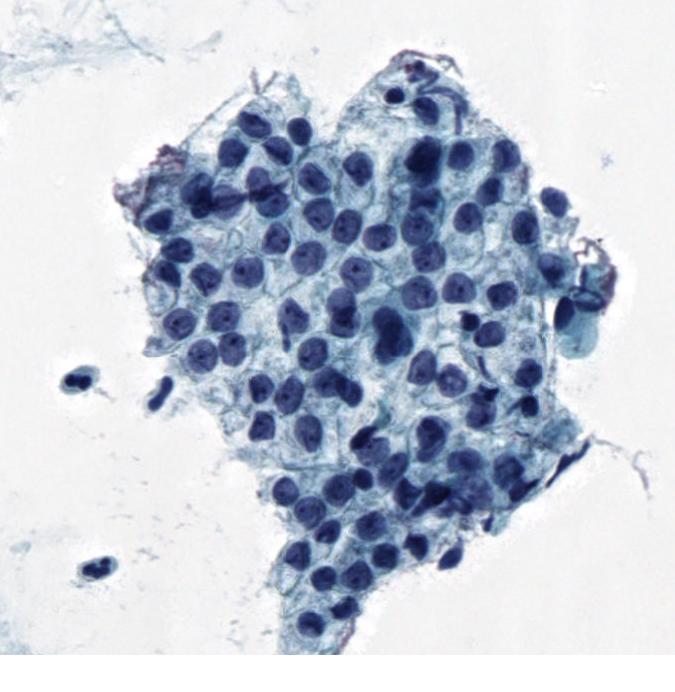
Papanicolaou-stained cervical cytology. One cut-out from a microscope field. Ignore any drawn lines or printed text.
This shows endocervical cell(s).